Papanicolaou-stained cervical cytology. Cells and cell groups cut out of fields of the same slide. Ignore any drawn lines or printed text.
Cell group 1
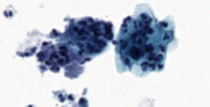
{"finding": "neutrophil(s)"}
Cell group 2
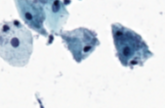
{"finding": "Gardnerella vaginalis", "category": "organism"}
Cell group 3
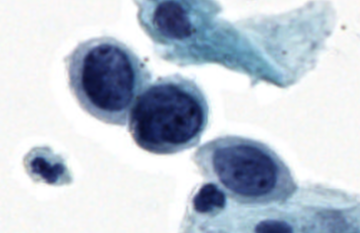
{"finding": "HSIL", "category": "epithelial cell abnormality, squamous"}